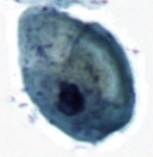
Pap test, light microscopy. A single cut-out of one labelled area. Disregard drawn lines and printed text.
{"finding": "pregnancy-associated change", "category": "non-neoplastic finding"}